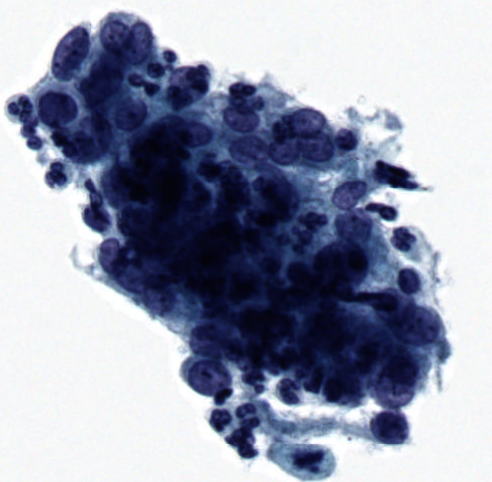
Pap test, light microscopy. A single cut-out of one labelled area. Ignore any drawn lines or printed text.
The finding here is high-grade squamous intraepithelial lesion (HSIL).